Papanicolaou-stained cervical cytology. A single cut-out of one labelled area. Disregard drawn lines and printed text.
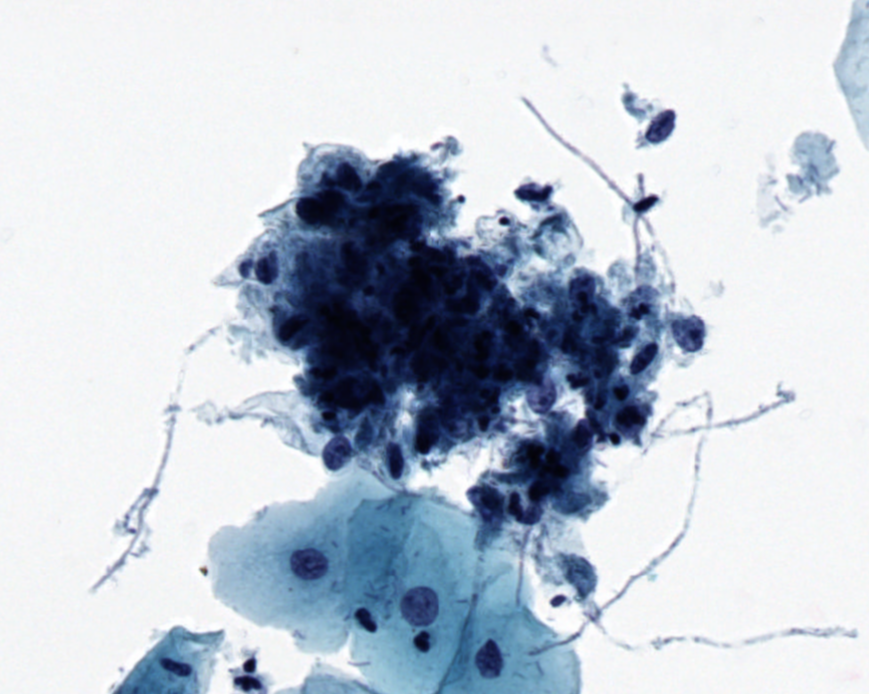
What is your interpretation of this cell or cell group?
Candida spp. Category: organism.